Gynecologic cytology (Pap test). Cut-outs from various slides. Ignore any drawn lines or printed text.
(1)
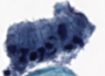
Finding: endocervical cell(s)
Category: normal cellular component
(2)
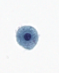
Finding: squamous metaplasia
Category: non-neoplastic finding
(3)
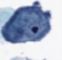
Finding: Gardnerella vaginalis
Category: organism
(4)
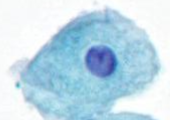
Finding: intermediate squamous cell(s)
Category: normal cellular component
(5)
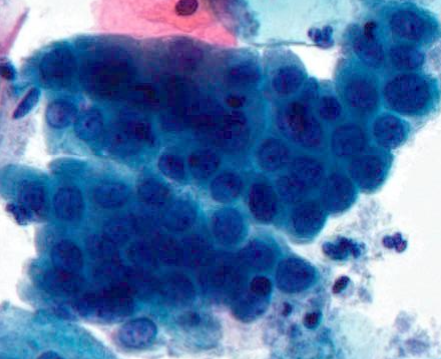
Finding: endocervical cell(s)
Category: normal cellular component